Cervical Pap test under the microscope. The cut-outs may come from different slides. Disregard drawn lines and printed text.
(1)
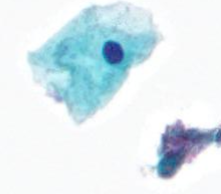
Finding: superficial squamous cell(s)
Category: normal cellular component
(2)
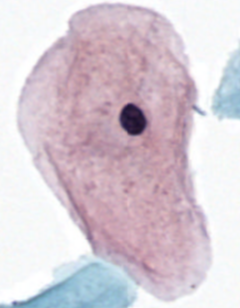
Finding: superficial squamous cell(s)
Category: normal cellular component
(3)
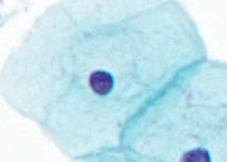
Finding: superficial squamous cell(s)
Category: normal cellular component